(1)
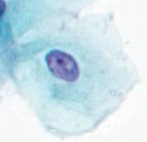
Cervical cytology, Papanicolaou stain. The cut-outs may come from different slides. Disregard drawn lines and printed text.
Intermediate squamous cell(s). Category: normal cellular component.
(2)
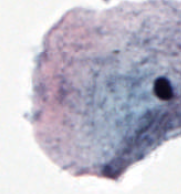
Superficial squamous cell(s). Category: normal cellular component.
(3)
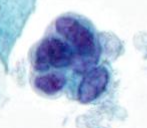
Interpretation: atypical glandular cells, NOS.